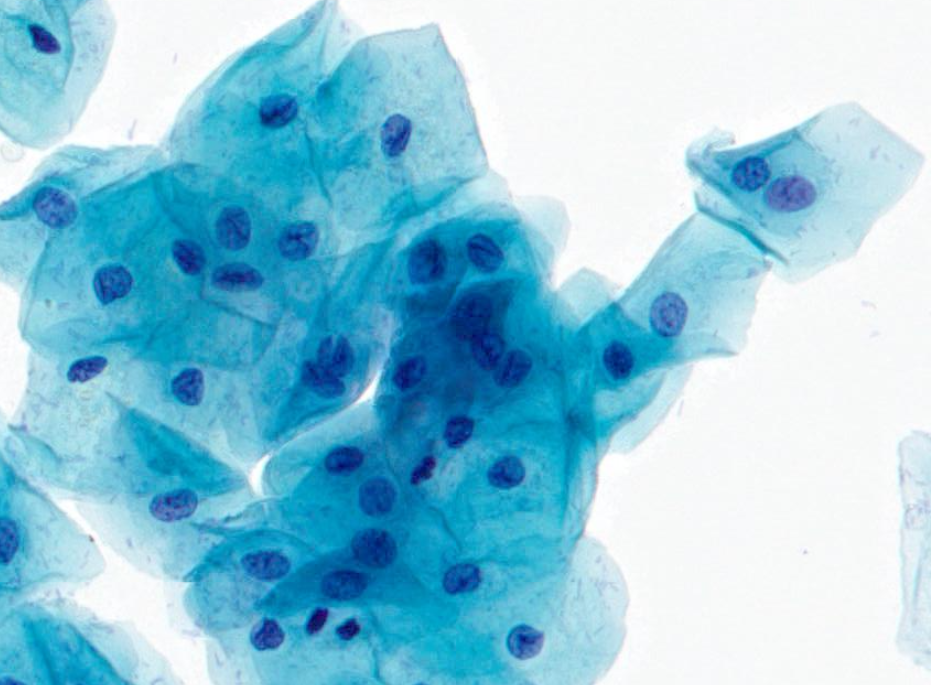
Papanicolaou-stained cervical cytology.
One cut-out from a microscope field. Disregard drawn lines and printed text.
Interpretation: intermediate squamous cell(s).